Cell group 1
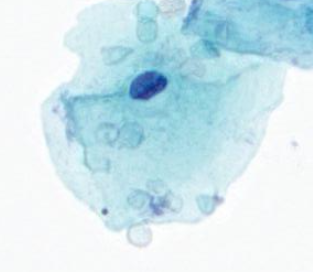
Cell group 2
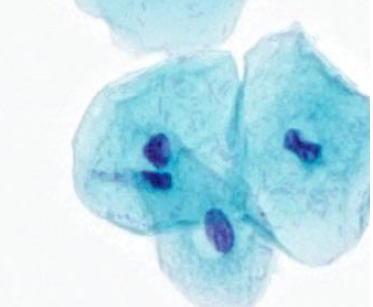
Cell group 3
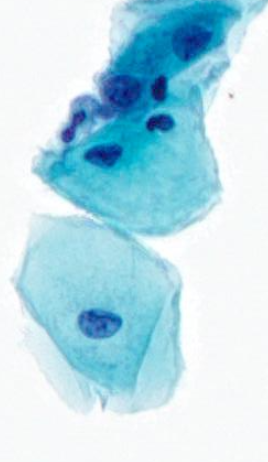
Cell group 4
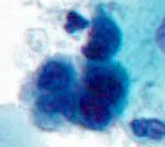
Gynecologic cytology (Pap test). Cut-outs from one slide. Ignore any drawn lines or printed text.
{"cell_group_1": "intermediate squamous cell(s)", "cell_group_2": "superficial squamous cell(s)", "cell_group_3": "intermediate squamous cell(s)", "cell_group_4": "HSV-infected cell(s)"}